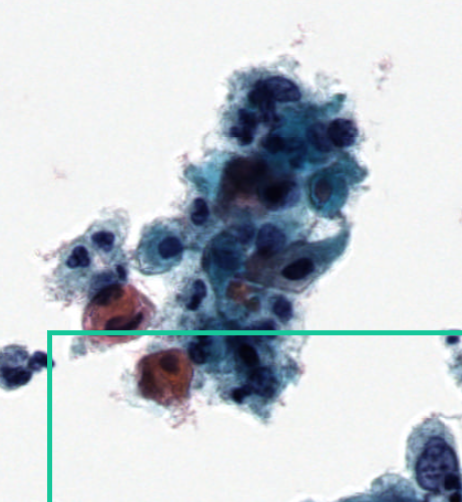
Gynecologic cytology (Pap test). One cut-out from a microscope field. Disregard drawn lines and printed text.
Seen here: HSIL (category: epithelial cell abnormality, squamous).